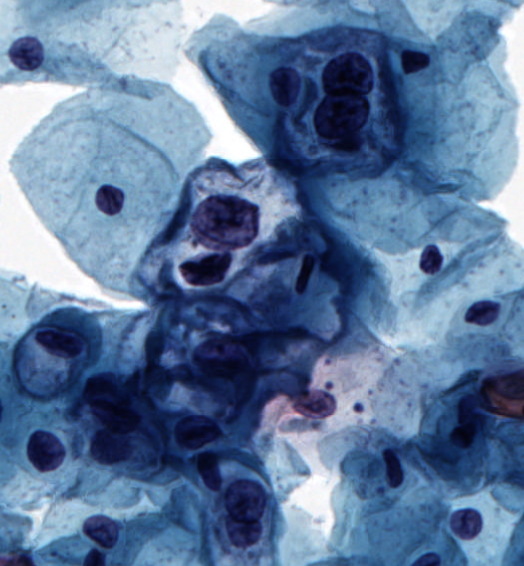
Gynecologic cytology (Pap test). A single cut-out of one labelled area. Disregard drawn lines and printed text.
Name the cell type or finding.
LSIL.